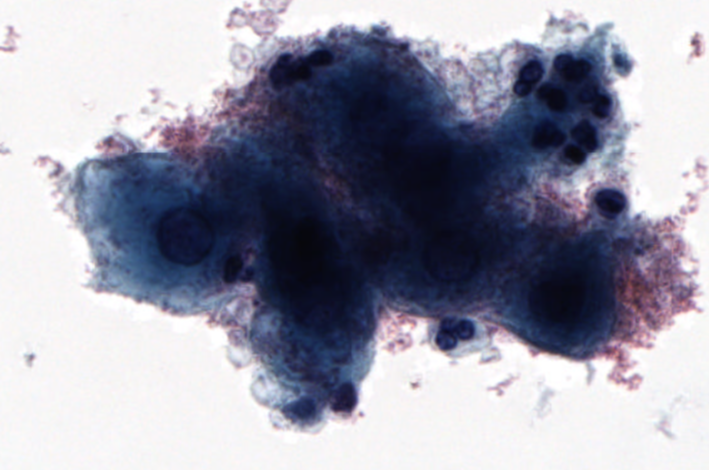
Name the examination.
Pap test, light microscopy.
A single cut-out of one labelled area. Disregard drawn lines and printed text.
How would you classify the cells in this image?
HSV-infected cell(s). Category: organism.